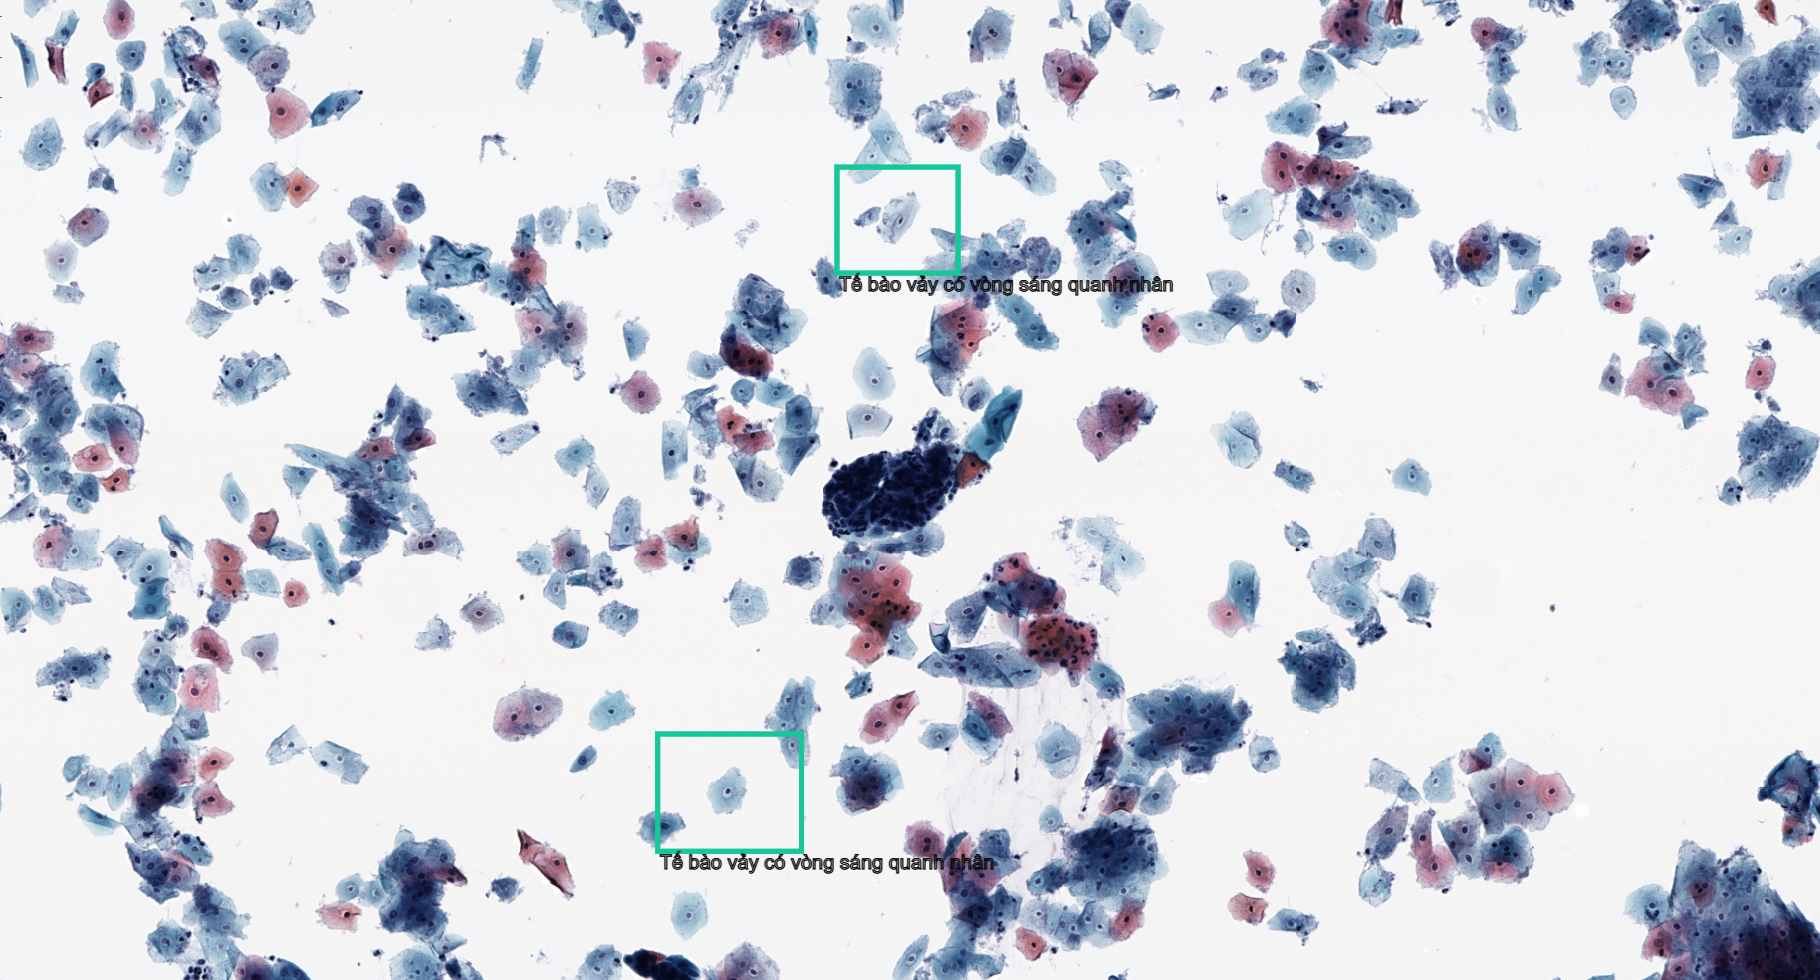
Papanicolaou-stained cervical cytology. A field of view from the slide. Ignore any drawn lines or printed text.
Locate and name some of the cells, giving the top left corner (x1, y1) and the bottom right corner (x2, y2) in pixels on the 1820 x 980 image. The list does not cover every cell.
- x1=658, y1=734, x2=802, y2=851: squamous cell(s) with a perinuclear halo
- x1=801, y1=427, x2=980, y2=554: endometrial cells
- x1=818, y1=326, x2=923, y2=422: squamous cell(s) with a perinuclear halo
- x1=837, y1=167, x2=958, y2=273: squamous cell(s) with a perinuclear halo
- x1=1329, y1=409, x2=1505, y2=547: squamous cell(s) with a perinuclear halo